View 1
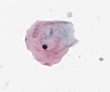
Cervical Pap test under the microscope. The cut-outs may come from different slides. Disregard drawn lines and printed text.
Superficial squamous cell(s).
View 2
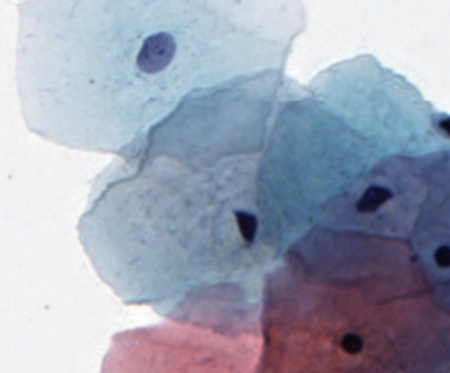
This shows superficial squamous cell(s).
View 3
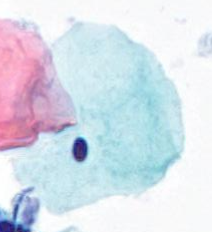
The finding here is superficial squamous cell(s).
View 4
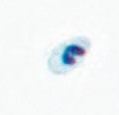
Polymorphonuclear neutrophil(s).